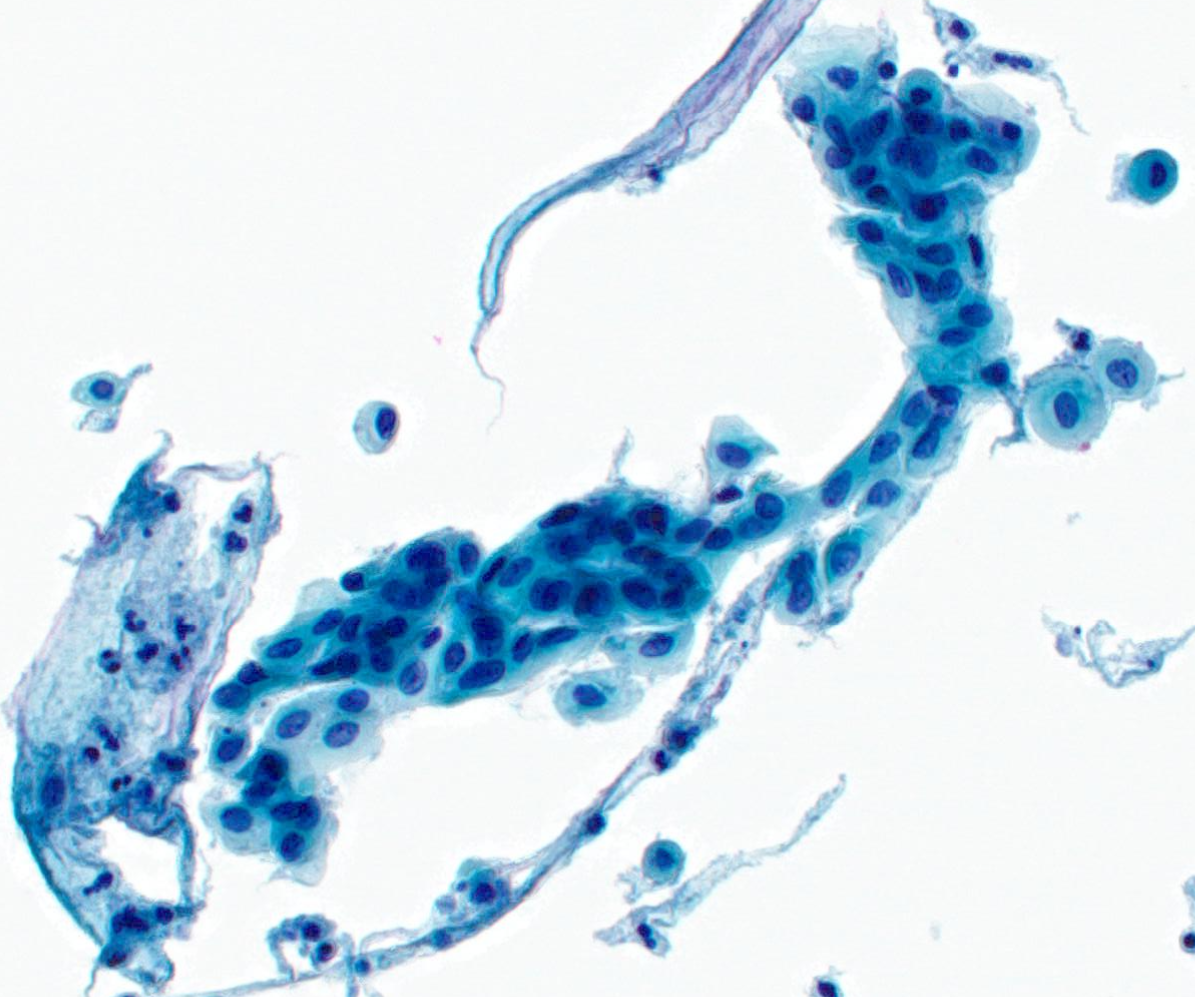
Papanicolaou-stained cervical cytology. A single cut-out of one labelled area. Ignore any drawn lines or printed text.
{"finding": "parabasal cell(s)", "category": "normal cellular component"}